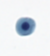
Cervical cytology, Papanicolaou stain.
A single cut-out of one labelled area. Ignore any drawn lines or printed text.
Finding: squamous metaplasia
Category: non-neoplastic finding